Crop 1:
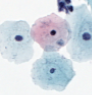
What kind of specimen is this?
Papanicolaou-stained cervical cytology.
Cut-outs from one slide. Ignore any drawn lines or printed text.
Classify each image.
The finding here is superficial squamous cell(s).
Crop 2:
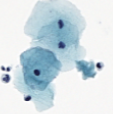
Read as superficial squamous cell(s).
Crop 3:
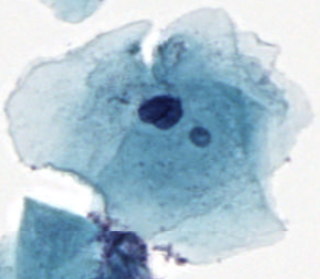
This shows intermediate squamous cell(s).
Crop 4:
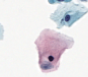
This shows superficial squamous cell(s).
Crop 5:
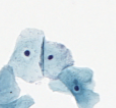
Read as superficial squamous cell(s).